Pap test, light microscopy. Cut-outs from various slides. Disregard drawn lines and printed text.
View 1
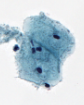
This shows superficial squamous cell(s).
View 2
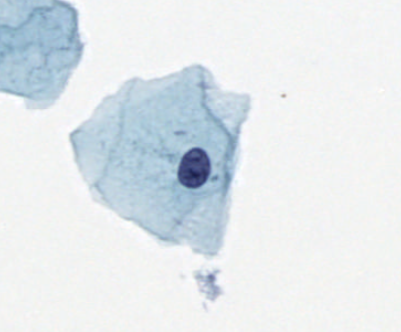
Interpretation: intermediate squamous cell(s).
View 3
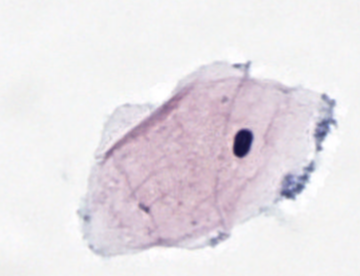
The finding here is superficial squamous cell(s).